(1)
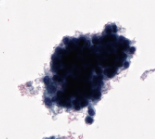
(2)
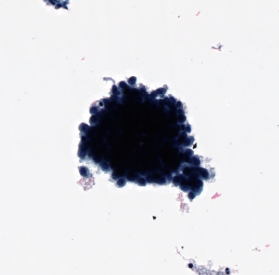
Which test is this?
Pap test, light microscopy.
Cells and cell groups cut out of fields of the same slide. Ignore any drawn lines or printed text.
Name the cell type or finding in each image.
Image 1: squamous cell carcinoma (SCC)
Image 2: parabasal cell(s)